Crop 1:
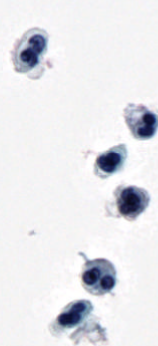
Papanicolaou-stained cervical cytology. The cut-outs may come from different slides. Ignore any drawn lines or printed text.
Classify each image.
Interpretation: neutrophil(s).
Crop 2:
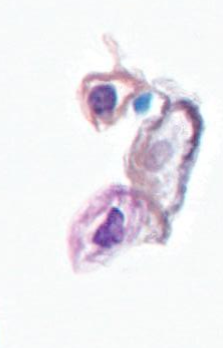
This shows low-grade squamous intraepithelial lesion (LSIL).
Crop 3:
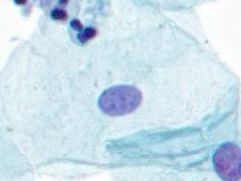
Intermediate squamous cell(s). Category: normal cellular component.
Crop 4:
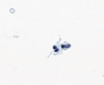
The finding here is neutrophil(s).
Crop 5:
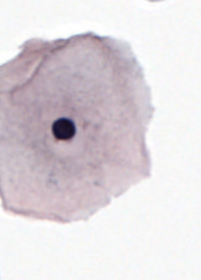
Seen here: superficial squamous cell(s) (category: normal cellular component).